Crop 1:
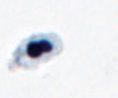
Cervical Pap test under the microscope.
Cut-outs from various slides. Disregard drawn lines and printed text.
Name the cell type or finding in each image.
Read as polymorphonuclear neutrophil(s).
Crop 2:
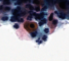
The finding here is ASC-H.
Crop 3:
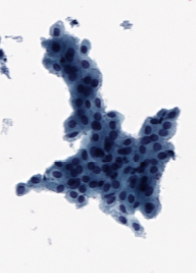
Seen here: parabasal cell(s) (category: normal cellular component).
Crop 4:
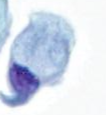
Endocervical glandular cell(s). Category: normal cellular component.
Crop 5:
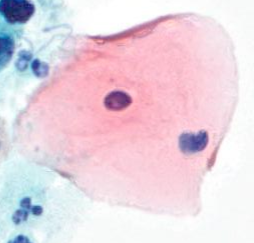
This shows superficial squamous cell(s).
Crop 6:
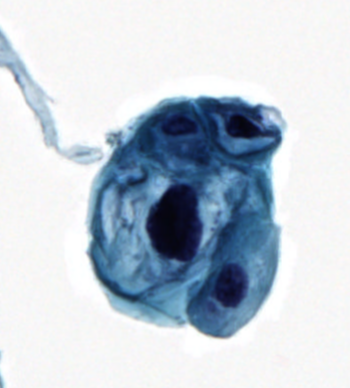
The finding here is low-grade squamous intraepithelial lesion (LSIL).
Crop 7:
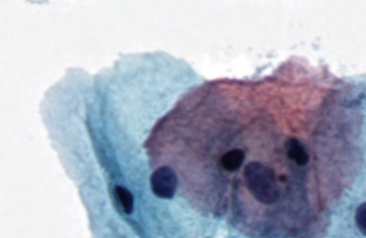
Superficial squamous cell(s). Category: normal cellular component.
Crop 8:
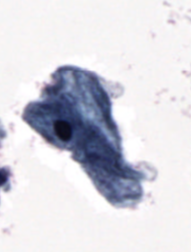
Superficial squamous cell(s).